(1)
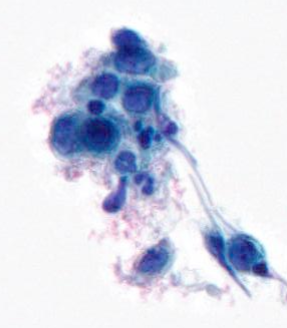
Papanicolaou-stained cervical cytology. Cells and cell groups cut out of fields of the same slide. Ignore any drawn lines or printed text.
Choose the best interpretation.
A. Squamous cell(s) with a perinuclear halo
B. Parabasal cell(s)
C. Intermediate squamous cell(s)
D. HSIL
D. HSIL
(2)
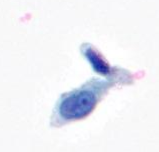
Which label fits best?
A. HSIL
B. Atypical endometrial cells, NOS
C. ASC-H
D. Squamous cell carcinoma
A. HSIL